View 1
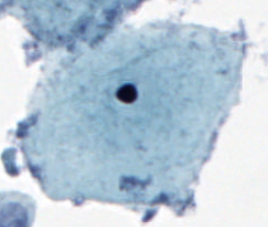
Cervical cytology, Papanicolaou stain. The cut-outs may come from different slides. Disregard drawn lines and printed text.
Superficial squamous cell(s). Category: normal cellular component.
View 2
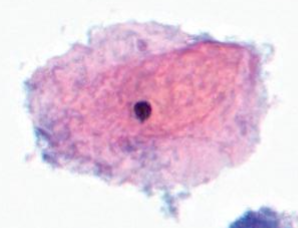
Superficial squamous cell(s).
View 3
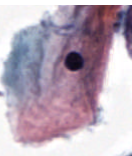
The finding here is superficial squamous cell(s).
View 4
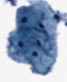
The finding here is Gardnerella vaginalis (shift in flora suggestive of bacterial vaginosis).
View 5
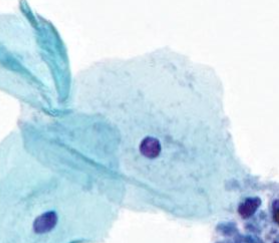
The finding here is intermediate squamous cell(s).
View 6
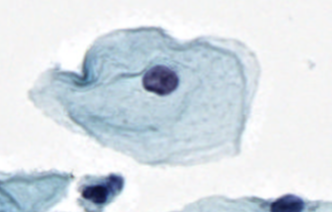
Seen here: intermediate squamous cell(s) (category: normal cellular component).
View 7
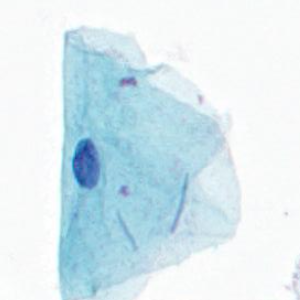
Interpretation: intermediate squamous cell(s).
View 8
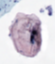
The finding here is superficial squamous cell(s).